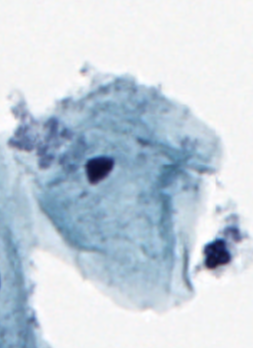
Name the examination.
Cervical Pap test under the microscope.
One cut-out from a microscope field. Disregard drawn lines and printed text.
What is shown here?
This shows Gardnerella vaginalis.